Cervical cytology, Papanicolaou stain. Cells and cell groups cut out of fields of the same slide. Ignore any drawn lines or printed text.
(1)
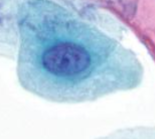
The finding here is squamous metaplasia.
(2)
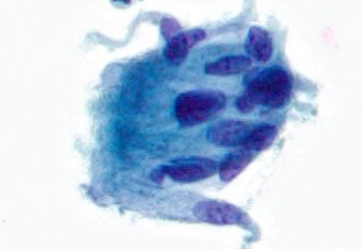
This shows endocervical glandular cell(s).
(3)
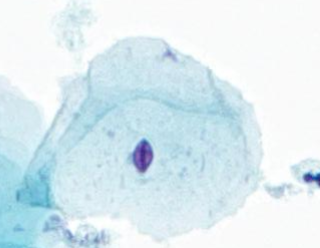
Interpretation: intermediate squamous cell(s).
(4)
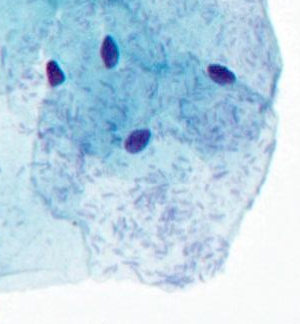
Read as superficial squamous cell(s).
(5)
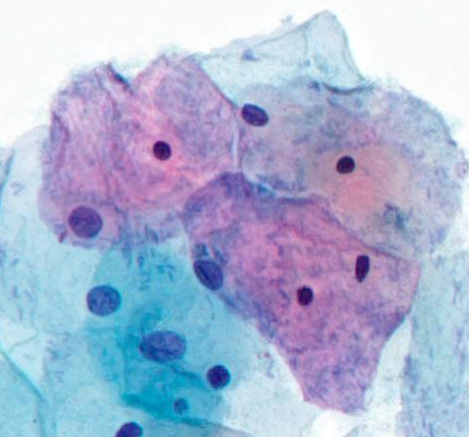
Interpretation: Gardnerella vaginalis (shift in flora suggestive of bacterial vaginosis).